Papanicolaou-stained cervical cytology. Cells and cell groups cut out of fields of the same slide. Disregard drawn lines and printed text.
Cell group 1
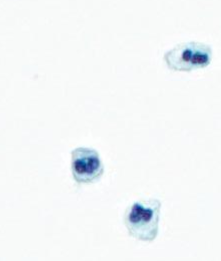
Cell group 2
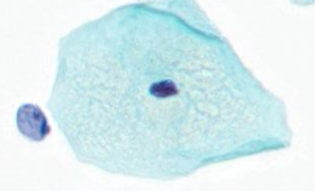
{"cell_group_1": "neutrophil(s)", "cell_group_2": "intermediate squamous cell(s)"}